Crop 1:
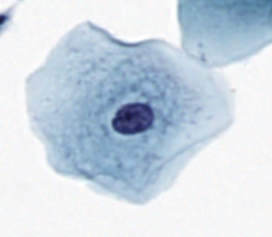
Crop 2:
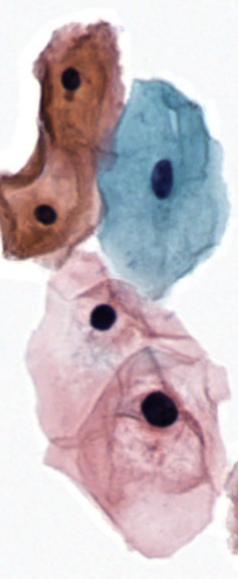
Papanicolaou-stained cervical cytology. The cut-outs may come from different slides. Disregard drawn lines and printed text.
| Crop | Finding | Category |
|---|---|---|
| 1 | intermediate squamous cell(s) | normal cellular component |
| 2 | superficial squamous cell(s) | normal cellular component |